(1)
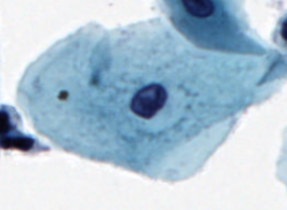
Cervical Pap test under the microscope.
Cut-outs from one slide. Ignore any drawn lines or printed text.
Interpretation: intermediate squamous cell(s).
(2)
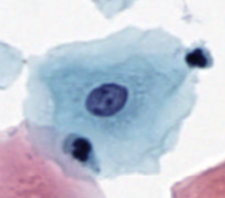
Intermediate squamous cell(s).
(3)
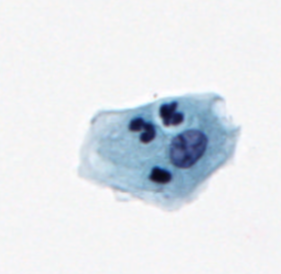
Seen here: intermediate squamous cell(s) (category: normal cellular component).